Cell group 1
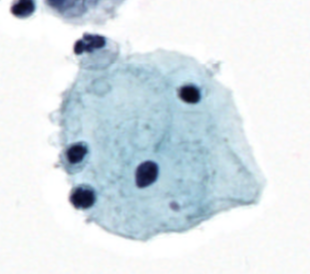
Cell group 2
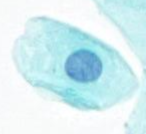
Papanicolaou-stained cervical cytology.
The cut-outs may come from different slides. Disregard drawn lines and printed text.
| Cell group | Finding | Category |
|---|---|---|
| 1 | superficial squamous cell(s) | normal cellular component |
| 2 | parabasal cell(s) | normal cellular component |